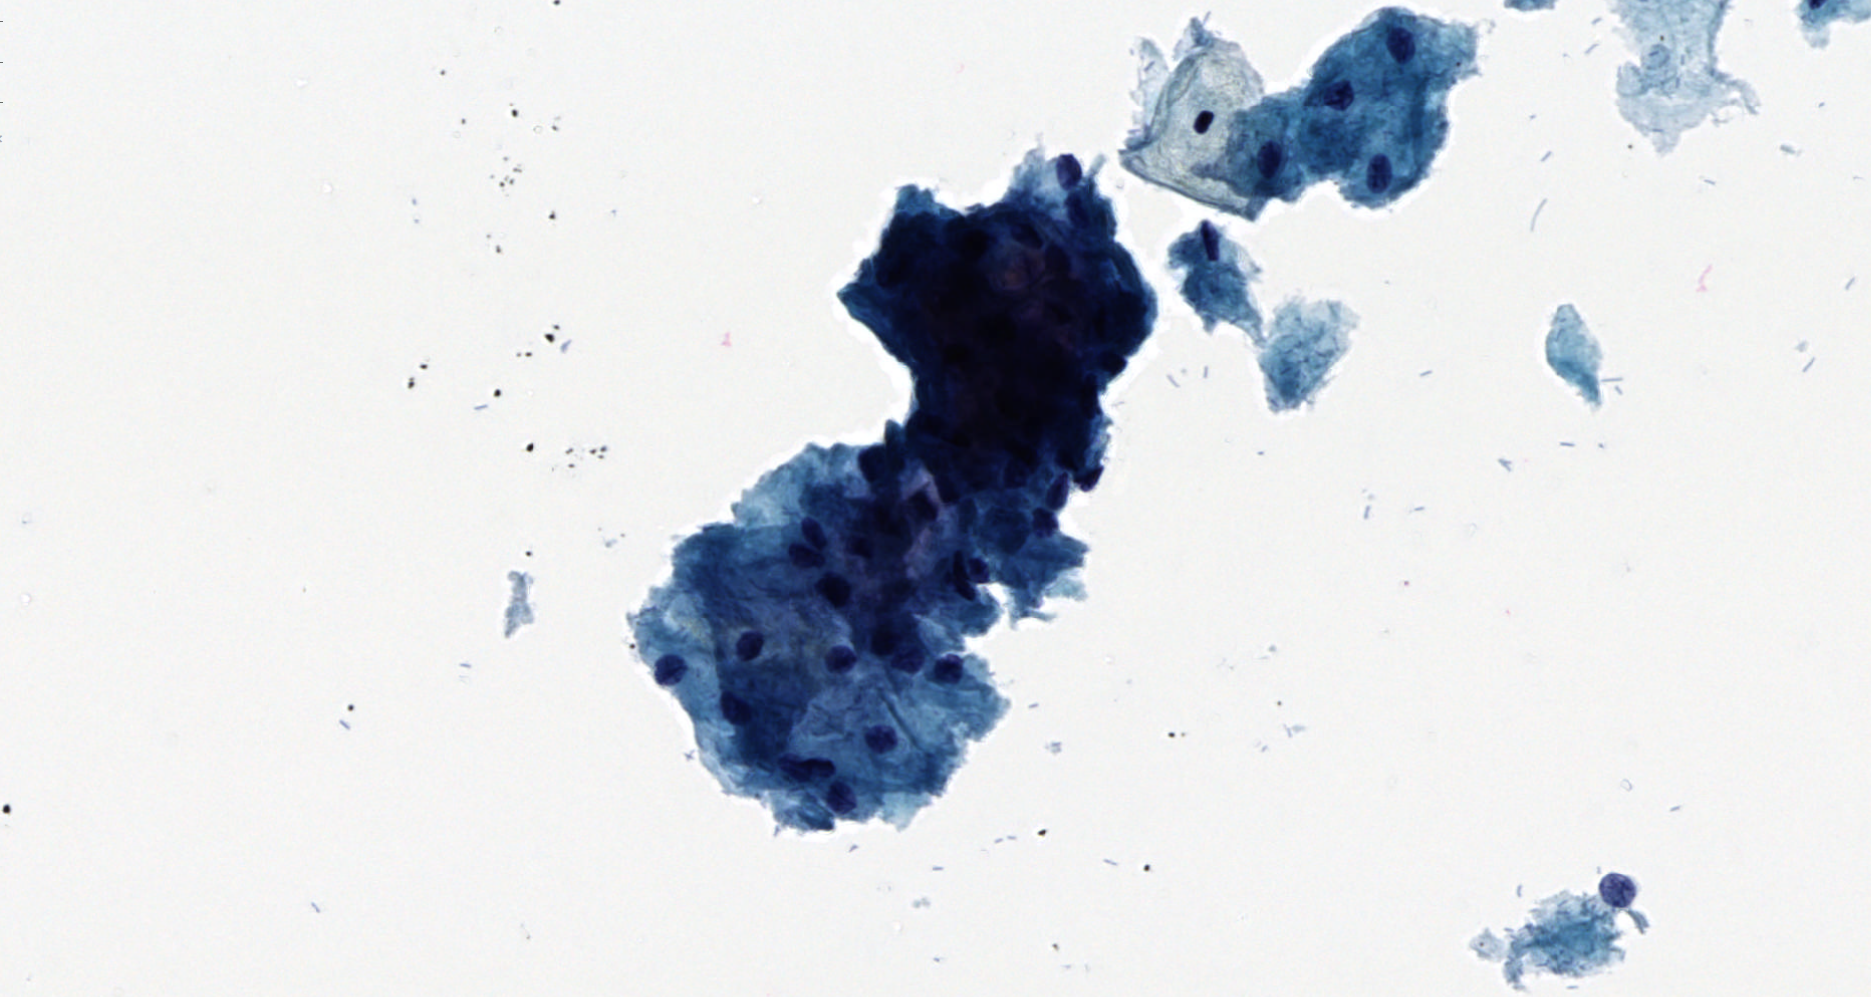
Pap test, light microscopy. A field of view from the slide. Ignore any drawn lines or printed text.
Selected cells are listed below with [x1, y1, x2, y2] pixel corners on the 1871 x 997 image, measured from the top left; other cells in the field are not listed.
Intermediate squamous cell(s) at [1102, 30, 1303, 229]